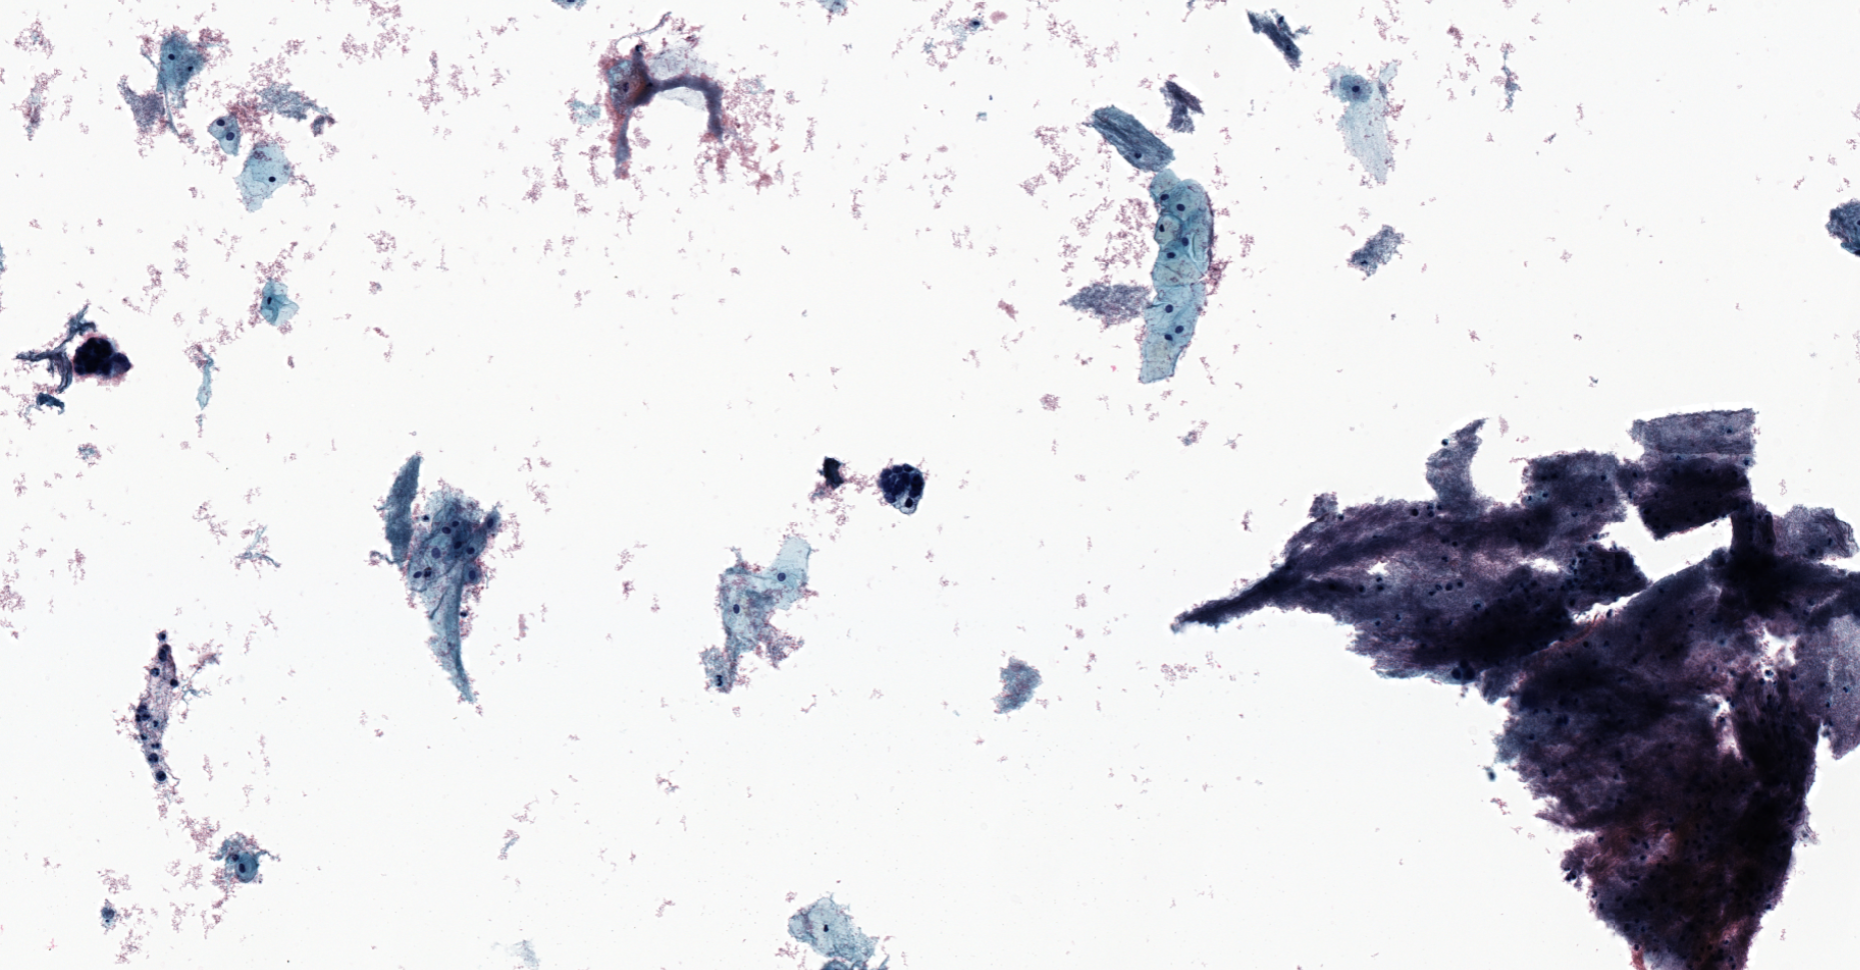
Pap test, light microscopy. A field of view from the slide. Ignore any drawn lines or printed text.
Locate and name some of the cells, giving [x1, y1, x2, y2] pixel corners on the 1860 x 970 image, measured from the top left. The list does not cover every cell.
Squamous metaplasia at [189, 92, 260, 175]
Squamous metaplasia at [210, 832, 286, 901]